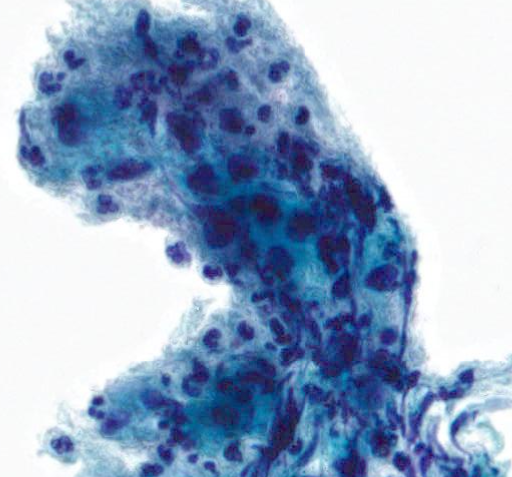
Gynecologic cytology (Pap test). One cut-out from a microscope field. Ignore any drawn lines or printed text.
Read as polymorphonuclear neutrophil(s).